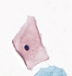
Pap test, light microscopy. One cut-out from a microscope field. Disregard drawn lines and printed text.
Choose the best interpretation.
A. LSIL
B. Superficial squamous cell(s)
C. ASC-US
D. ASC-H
B. Superficial squamous cell(s)